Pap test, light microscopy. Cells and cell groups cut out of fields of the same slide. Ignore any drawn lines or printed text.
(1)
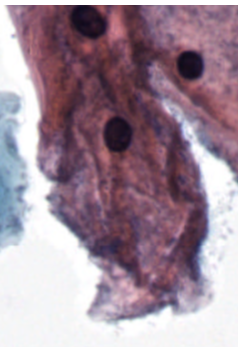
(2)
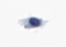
Image 1: superficial squamous cell(s)
Image 2: endocervical glandular cell(s)